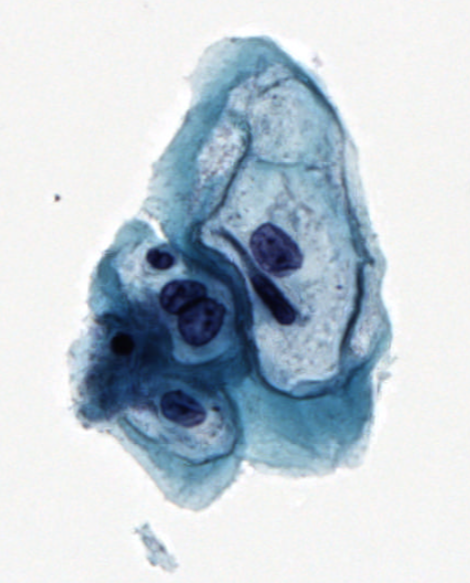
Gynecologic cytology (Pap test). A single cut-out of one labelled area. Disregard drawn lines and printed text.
Finding: LSIL
Category: epithelial cell abnormality, squamous